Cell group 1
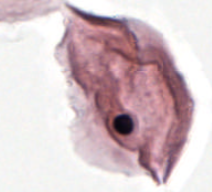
Cervical cytology, Papanicolaou stain.
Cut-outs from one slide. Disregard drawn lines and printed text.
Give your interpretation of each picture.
This shows superficial squamous cell(s).
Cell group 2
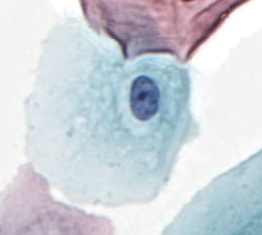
The finding here is intermediate squamous cell(s).
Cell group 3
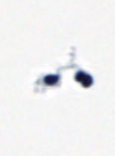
Interpretation: neutrophil(s).
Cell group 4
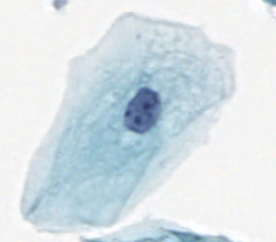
The finding here is intermediate squamous cell(s).
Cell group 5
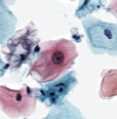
Squamous cell(s) with repair. Category: non-neoplastic finding.